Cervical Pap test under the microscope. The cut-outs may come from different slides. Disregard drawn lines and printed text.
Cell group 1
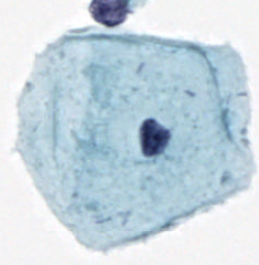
{"finding": "intermediate squamous cell(s)", "category": "normal cellular component"}
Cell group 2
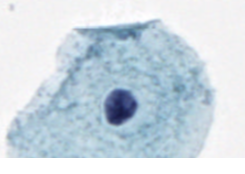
{"finding": "intermediate squamous cell(s)", "category": "normal cellular component"}
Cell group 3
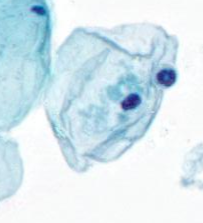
{"finding": "superficial squamous cell(s)", "category": "normal cellular component"}